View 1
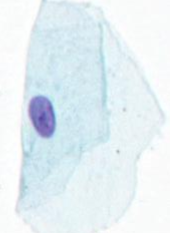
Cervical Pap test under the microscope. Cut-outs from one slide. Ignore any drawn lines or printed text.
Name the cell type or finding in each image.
Seen here: intermediate squamous cell(s) (category: normal cellular component).
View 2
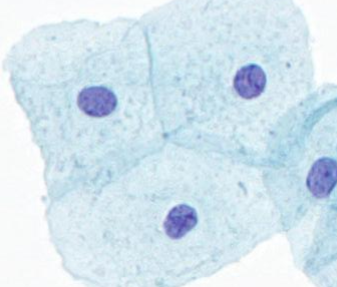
Seen here: intermediate squamous cell(s) (category: normal cellular component).
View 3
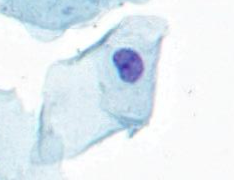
Read as intermediate squamous cell(s).
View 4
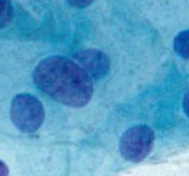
ASC-US. Category: epithelial cell abnormality, squamous.
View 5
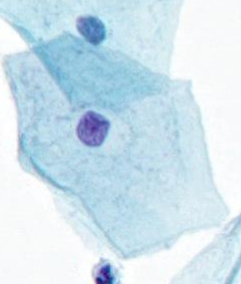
Read as intermediate squamous cell(s).
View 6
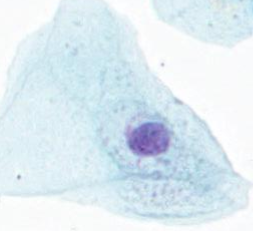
This shows intermediate squamous cell(s).